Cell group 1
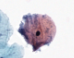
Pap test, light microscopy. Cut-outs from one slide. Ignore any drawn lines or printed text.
Seen here: superficial squamous cell(s) (category: normal cellular component).
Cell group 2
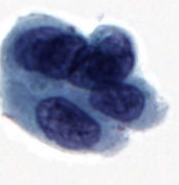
Interpretation: high-grade squamous intraepithelial lesion (HSIL).
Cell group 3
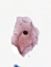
Superficial squamous cell(s).
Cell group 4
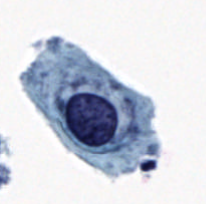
Interpretation: LSIL.
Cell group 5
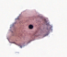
Superficial squamous cell(s). Category: normal cellular component.